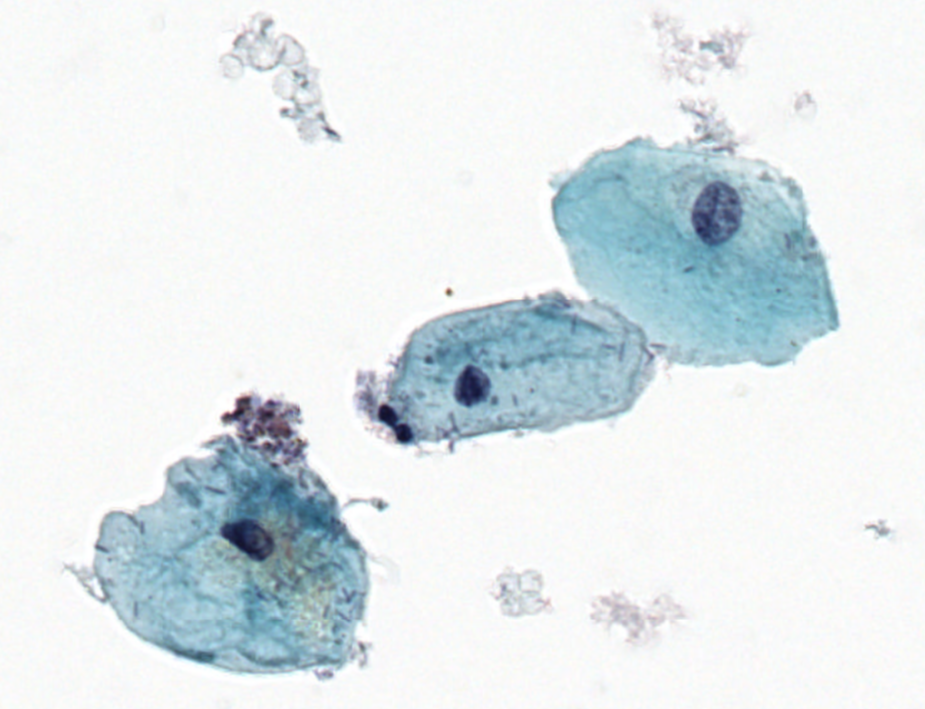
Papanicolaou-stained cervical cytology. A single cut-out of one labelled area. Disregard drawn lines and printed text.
Intermediate squamous cell(s).